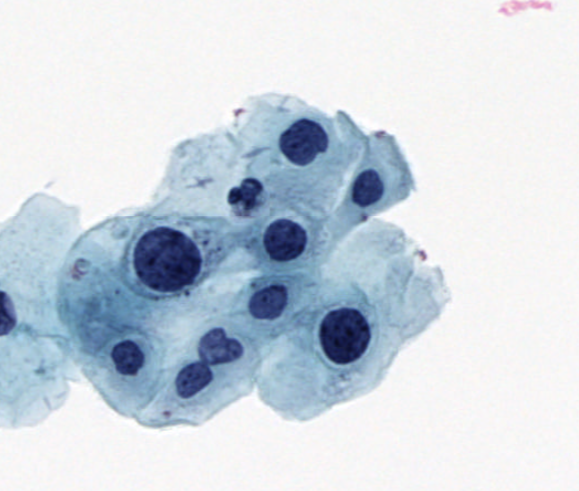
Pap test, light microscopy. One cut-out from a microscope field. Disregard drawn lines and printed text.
Read as LSIL.